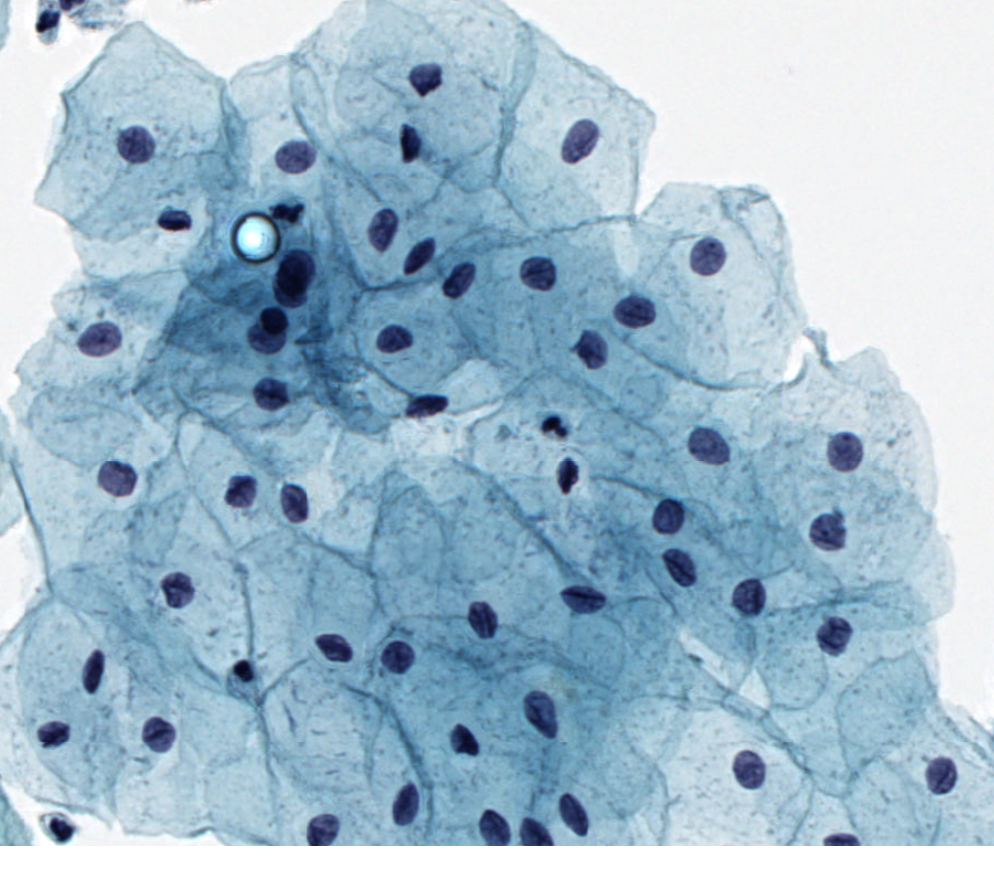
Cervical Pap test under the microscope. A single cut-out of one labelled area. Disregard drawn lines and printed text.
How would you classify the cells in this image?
Read as intermediate squamous cell(s).